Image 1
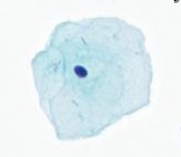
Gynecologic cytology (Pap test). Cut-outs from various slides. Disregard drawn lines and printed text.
Superficial squamous cell(s). Category: normal cellular component.
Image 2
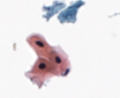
Seen here: keratotic change (category: non-neoplastic finding).
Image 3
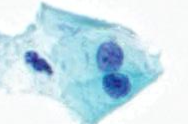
Intermediate squamous cell(s).
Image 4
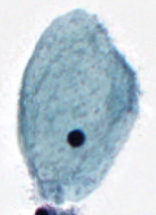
Interpretation: superficial squamous cell(s).